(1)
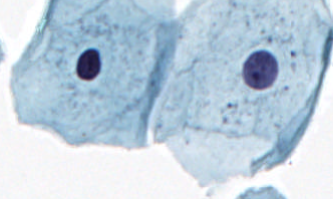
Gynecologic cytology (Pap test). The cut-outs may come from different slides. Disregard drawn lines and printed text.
Intermediate squamous cell(s). Category: normal cellular component.
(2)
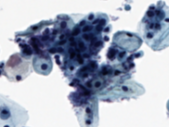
Read as ASC-H.
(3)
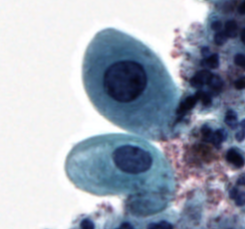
The finding here is parabasal cell(s).
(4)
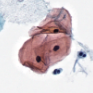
The finding here is superficial squamous cell(s).
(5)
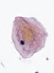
Superficial squamous cell(s).